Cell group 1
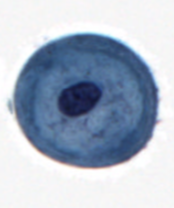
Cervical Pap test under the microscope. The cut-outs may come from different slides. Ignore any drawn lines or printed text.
Squamous metaplasia. Category: non-neoplastic finding.
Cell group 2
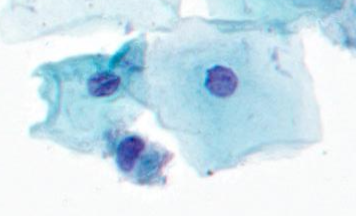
Intermediate squamous cell(s).
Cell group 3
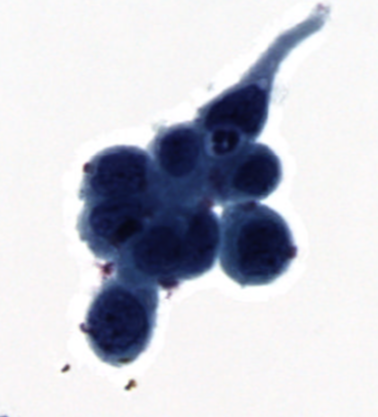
Interpretation: high-grade squamous intraepithelial lesion (HSIL).
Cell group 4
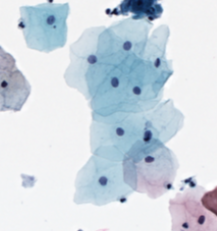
Seen here: intermediate squamous cell(s) (category: normal cellular component).
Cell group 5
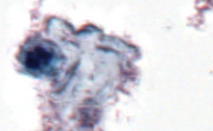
Interpretation: superficial squamous cell(s).